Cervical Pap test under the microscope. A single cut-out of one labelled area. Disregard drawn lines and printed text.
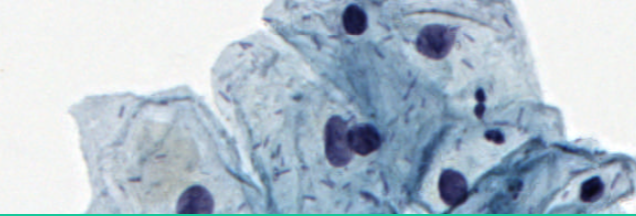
The finding here is intermediate squamous cell(s).